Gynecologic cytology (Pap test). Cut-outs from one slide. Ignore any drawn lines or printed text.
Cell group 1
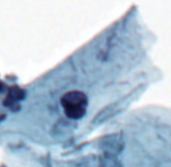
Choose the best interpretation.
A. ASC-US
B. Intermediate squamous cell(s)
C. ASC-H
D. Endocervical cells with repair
B. Intermediate squamous cell(s)
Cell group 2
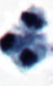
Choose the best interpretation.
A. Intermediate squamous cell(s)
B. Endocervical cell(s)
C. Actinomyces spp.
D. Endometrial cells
B. Endocervical cell(s)